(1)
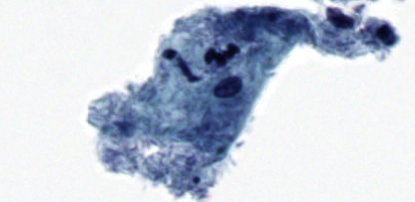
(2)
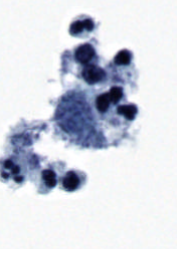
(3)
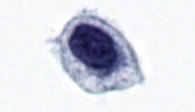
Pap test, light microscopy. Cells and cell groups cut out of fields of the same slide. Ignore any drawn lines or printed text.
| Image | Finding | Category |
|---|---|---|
| 1 | intermediate squamous cell(s) | normal cellular component |
| 2 | polymorphonuclear neutrophil(s) | - |
| 3 | HSIL | epithelial cell abnormality, squamous |